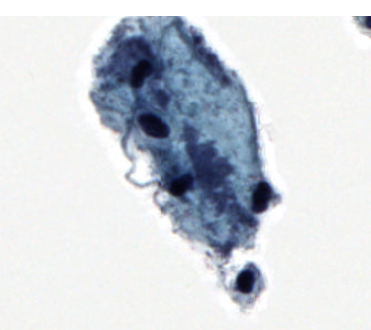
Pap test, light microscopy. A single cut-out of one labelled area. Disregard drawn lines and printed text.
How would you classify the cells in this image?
Seen here: shift in flora suggestive of bacterial vaginosis (category: organism).